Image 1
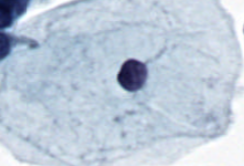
Gynecologic cytology (Pap test).
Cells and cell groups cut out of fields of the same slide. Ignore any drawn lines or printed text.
This shows intermediate squamous cell(s).
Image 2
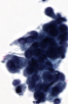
HSIL.
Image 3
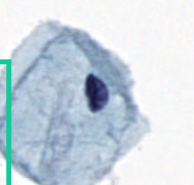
Interpretation: intermediate squamous cell(s).
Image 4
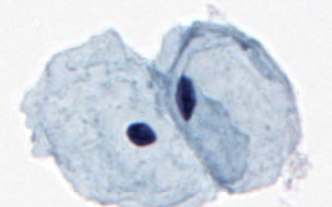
Seen here: superficial squamous cell(s) (category: normal cellular component).
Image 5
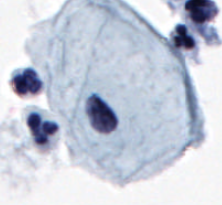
Intermediate squamous cell(s).
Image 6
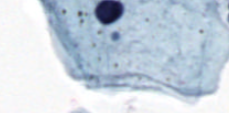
Superficial squamous cell(s).
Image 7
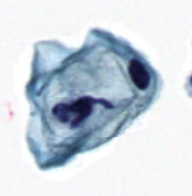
Seen here: superficial squamous cell(s) (category: normal cellular component).
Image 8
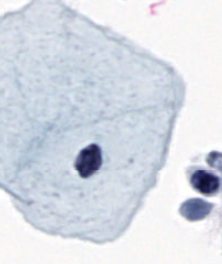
Interpretation: intermediate squamous cell(s).